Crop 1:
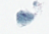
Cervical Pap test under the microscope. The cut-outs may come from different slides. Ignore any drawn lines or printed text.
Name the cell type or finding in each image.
Seen here: Trichomonas vaginalis (category: organism).
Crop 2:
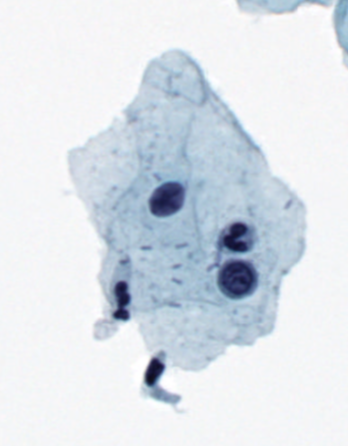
This shows intermediate squamous cell(s).
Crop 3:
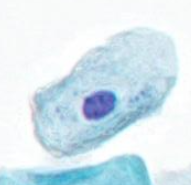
Seen here: atypical squamous cells of undetermined significance (ASC-US) (category: epithelial cell abnormality, squamous).
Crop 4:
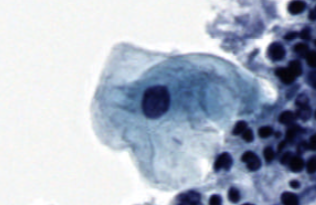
This shows intermediate squamous cell(s).
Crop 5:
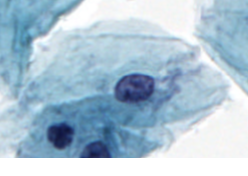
The finding here is intermediate squamous cell(s).
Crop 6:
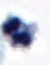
The finding here is neutrophil(s).